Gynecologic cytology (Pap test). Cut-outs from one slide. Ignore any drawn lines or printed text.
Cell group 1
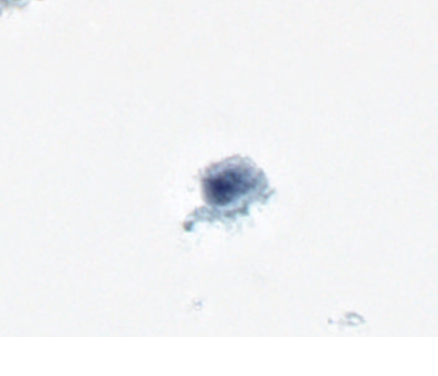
Trichomonas vaginalis. Category: organism.
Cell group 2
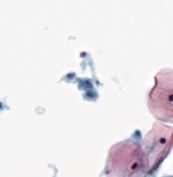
Trichomonas vaginalis. Category: organism.
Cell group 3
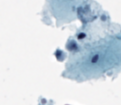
This shows Trichomonas vaginalis.
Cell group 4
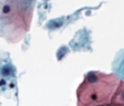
Interpretation: Trichomonas vaginalis.
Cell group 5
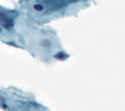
Trichomonas vaginalis. Category: organism.
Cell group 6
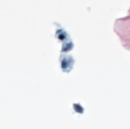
This shows Trichomonas vaginalis.